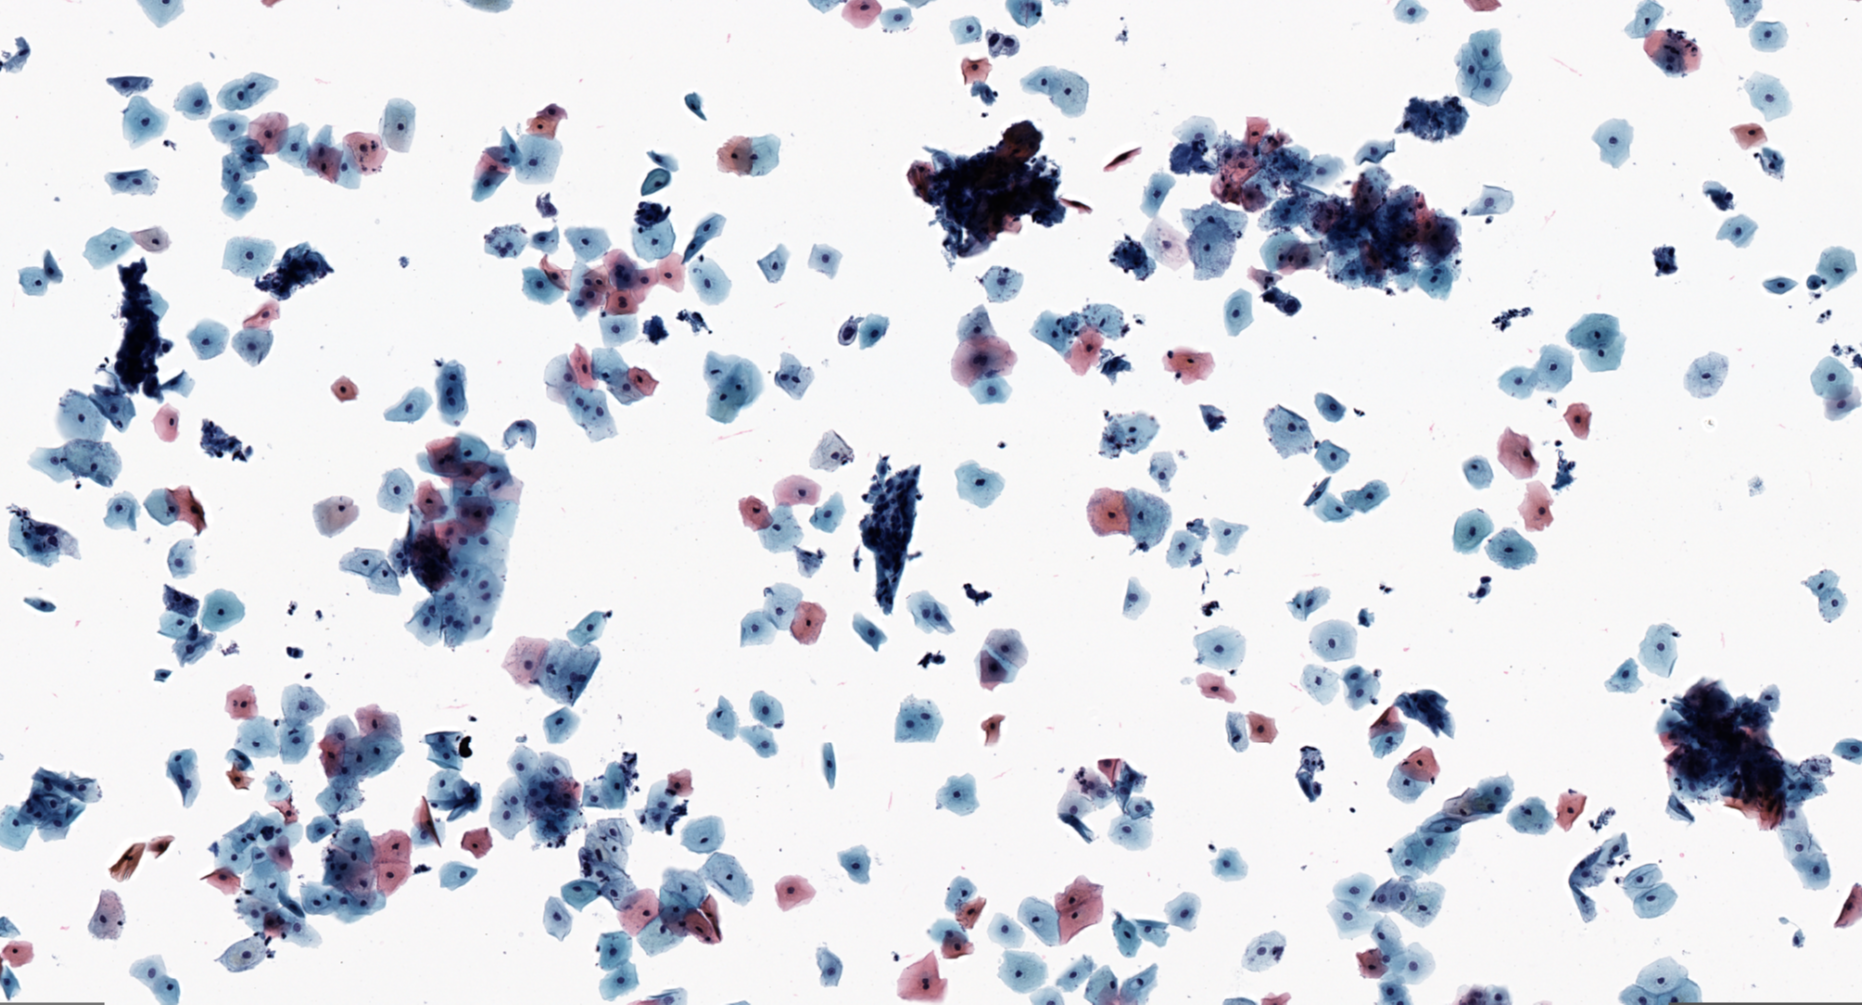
Papanicolaou-stained cervical cytology.
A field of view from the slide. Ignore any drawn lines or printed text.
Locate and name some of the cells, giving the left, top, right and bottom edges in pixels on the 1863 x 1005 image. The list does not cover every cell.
- left=102, top=252, right=190, bottom=412: endocervical glandular cell(s)
- left=853, top=427, right=941, bottom=626: endocervical glandular cell(s)
- left=1452, top=570, right=1504, bottom=615: endocervical glandular cell(s)